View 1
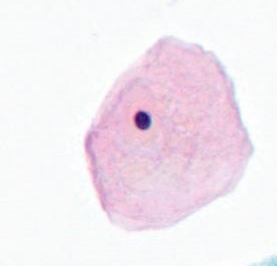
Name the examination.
Cervical cytology, Papanicolaou stain.
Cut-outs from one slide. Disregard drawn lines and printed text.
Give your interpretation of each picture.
Interpretation: superficial squamous cell(s).
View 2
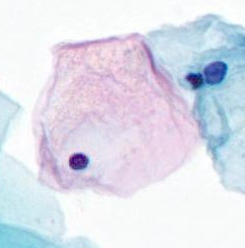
Interpretation: superficial squamous cell(s).
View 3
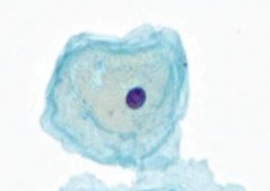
Superficial squamous cell(s).